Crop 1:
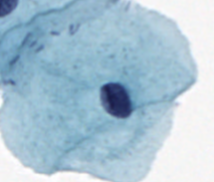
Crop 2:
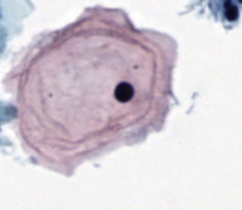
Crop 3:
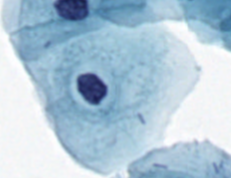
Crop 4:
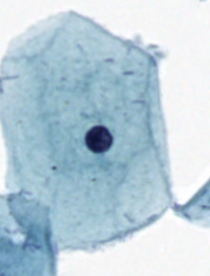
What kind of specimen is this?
Pap test, light microscopy.
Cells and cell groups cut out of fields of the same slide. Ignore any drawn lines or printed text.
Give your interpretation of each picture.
Crop 1: intermediate squamous cell(s)
Crop 2: superficial squamous cell(s)
Crop 3: intermediate squamous cell(s)
Crop 4: superficial squamous cell(s)